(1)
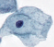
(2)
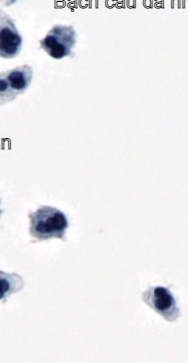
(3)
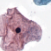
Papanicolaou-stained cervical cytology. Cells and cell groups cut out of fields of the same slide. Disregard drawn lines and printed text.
Image 1: squamous cell(s) with repair
Image 2: polymorphonuclear neutrophil(s)
Image 3: superficial squamous cell(s)